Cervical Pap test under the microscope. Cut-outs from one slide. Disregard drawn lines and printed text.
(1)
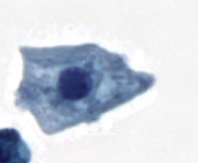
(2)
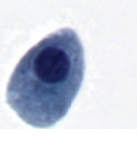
{"image_1": "intermediate squamous cell(s)", "image_2": "parabasal cell(s)"}